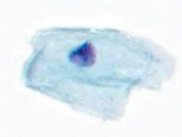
Gynecologic cytology (Pap test).
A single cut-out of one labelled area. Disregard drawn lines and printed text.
Read as intermediate squamous cell(s).